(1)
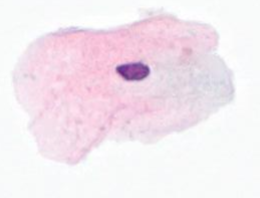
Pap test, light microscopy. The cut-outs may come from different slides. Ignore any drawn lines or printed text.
The finding here is superficial squamous cell(s).
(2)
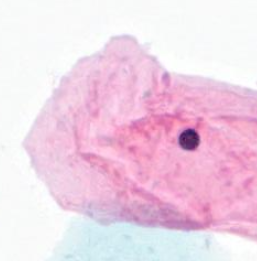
The finding here is superficial squamous cell(s).
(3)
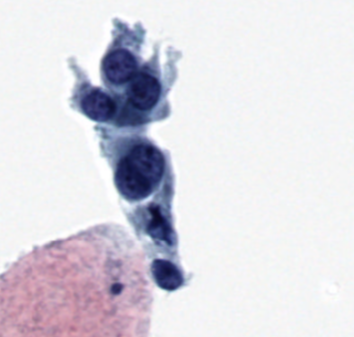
Interpretation: endocervical glandular cell(s).
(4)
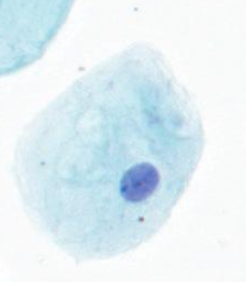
Intermediate squamous cell(s). Category: normal cellular component.
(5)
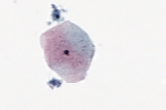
Superficial squamous cell(s).
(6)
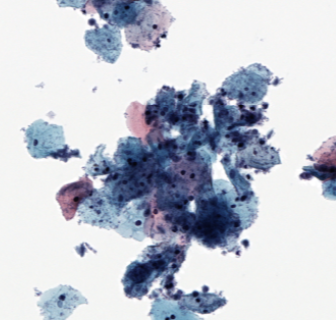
Seen here: shift in flora suggestive of bacterial vaginosis (category: organism).